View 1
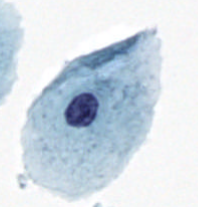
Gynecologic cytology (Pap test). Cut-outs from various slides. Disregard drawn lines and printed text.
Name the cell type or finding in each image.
Intermediate squamous cell(s). Category: normal cellular component.
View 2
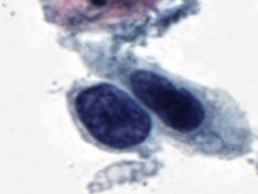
Read as high-grade squamous intraepithelial lesion (HSIL).
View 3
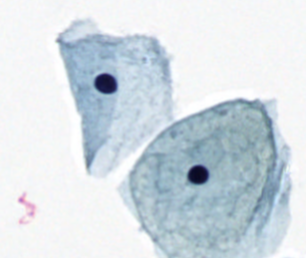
Interpretation: superficial squamous cell(s).
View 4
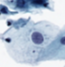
Seen here: ASC-US (category: epithelial cell abnormality, squamous).
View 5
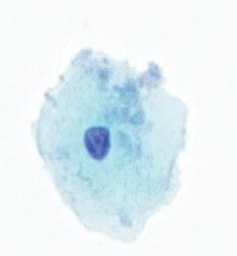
Seen here: intermediate squamous cell(s) (category: normal cellular component).
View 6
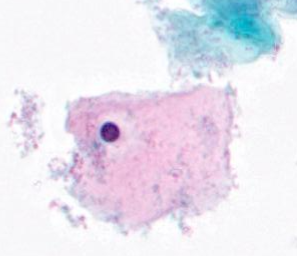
This shows superficial squamous cell(s).
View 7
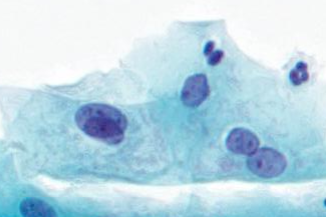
This shows intermediate squamous cell(s).
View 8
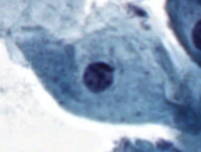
Read as intermediate squamous cell(s).